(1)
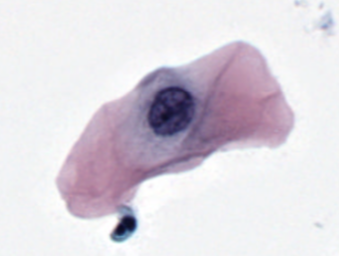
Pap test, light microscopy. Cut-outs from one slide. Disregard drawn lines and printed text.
Intermediate squamous cell(s). Category: normal cellular component.
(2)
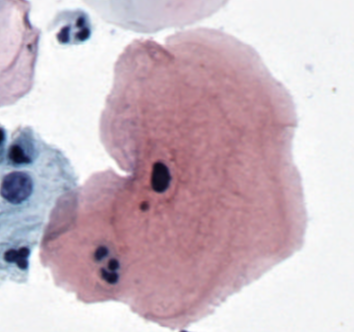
Seen here: superficial squamous cell(s) (category: normal cellular component).
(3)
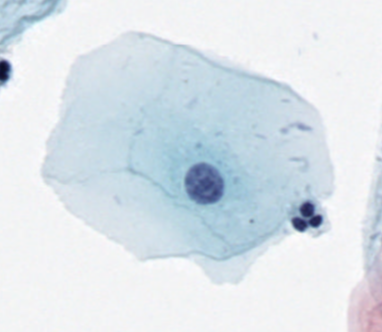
Read as intermediate squamous cell(s).
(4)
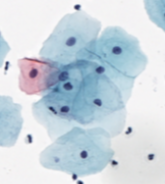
Intermediate squamous cell(s).
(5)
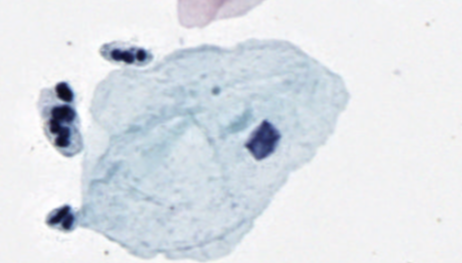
Interpretation: intermediate squamous cell(s).
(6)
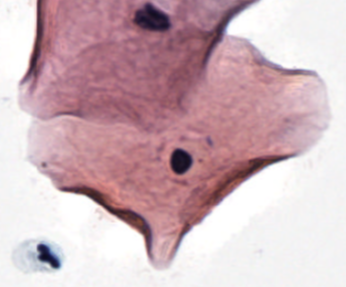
This shows superficial squamous cell(s).